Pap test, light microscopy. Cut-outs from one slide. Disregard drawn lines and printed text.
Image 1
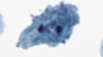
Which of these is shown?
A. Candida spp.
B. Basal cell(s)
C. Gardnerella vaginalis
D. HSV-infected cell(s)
C. Gardnerella vaginalis
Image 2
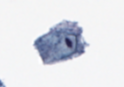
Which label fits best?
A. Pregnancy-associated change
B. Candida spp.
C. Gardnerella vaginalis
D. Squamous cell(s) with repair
C. Gardnerella vaginalis
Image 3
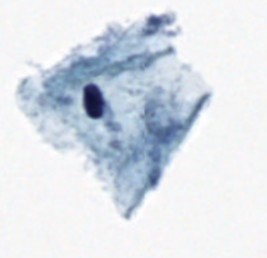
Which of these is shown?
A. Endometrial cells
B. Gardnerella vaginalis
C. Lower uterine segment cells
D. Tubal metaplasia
B. Gardnerella vaginalis